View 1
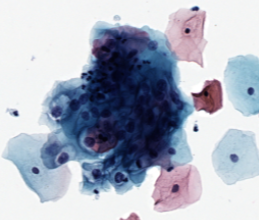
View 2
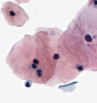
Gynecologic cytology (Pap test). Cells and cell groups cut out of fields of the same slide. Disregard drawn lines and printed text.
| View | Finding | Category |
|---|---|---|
| 1 | low-grade squamous intraepithelial lesion (LSIL) | epithelial cell abnormality, squamous |
| 2 | superficial squamous cell(s) | normal cellular component |